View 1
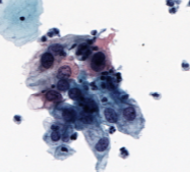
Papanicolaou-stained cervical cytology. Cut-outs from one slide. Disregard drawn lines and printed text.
Interpretation: high-grade squamous intraepithelial lesion (HSIL).
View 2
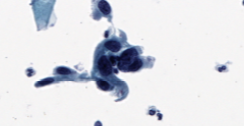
ASC-H. Category: epithelial cell abnormality, squamous.
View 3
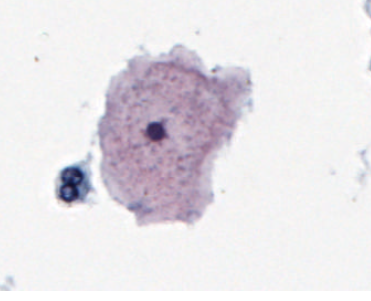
Interpretation: shift in flora suggestive of bacterial vaginosis.
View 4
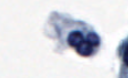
Neutrophil(s).
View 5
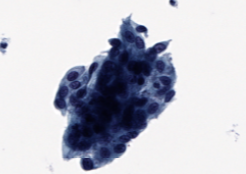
This shows ASC-H.
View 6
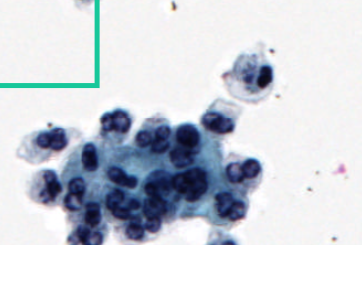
This shows neutrophil(s).